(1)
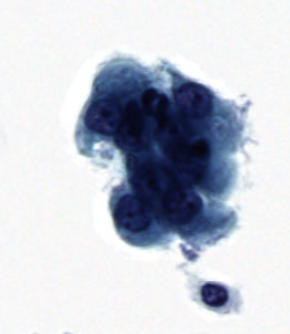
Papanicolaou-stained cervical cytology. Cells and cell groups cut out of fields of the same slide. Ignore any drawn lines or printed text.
{"finding": "squamous metaplasia", "category": "non-neoplastic finding"}
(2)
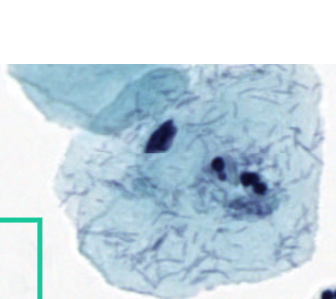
{"finding": "intermediate squamous cell(s)", "category": "normal cellular component"}
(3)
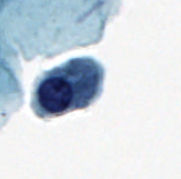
{"finding": "squamous metaplasia", "category": "non-neoplastic finding"}
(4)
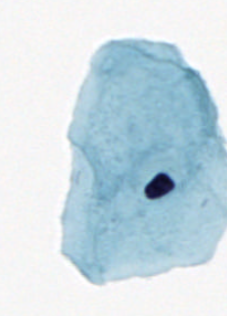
{"finding": "intermediate squamous cell(s)", "category": "normal cellular component"}